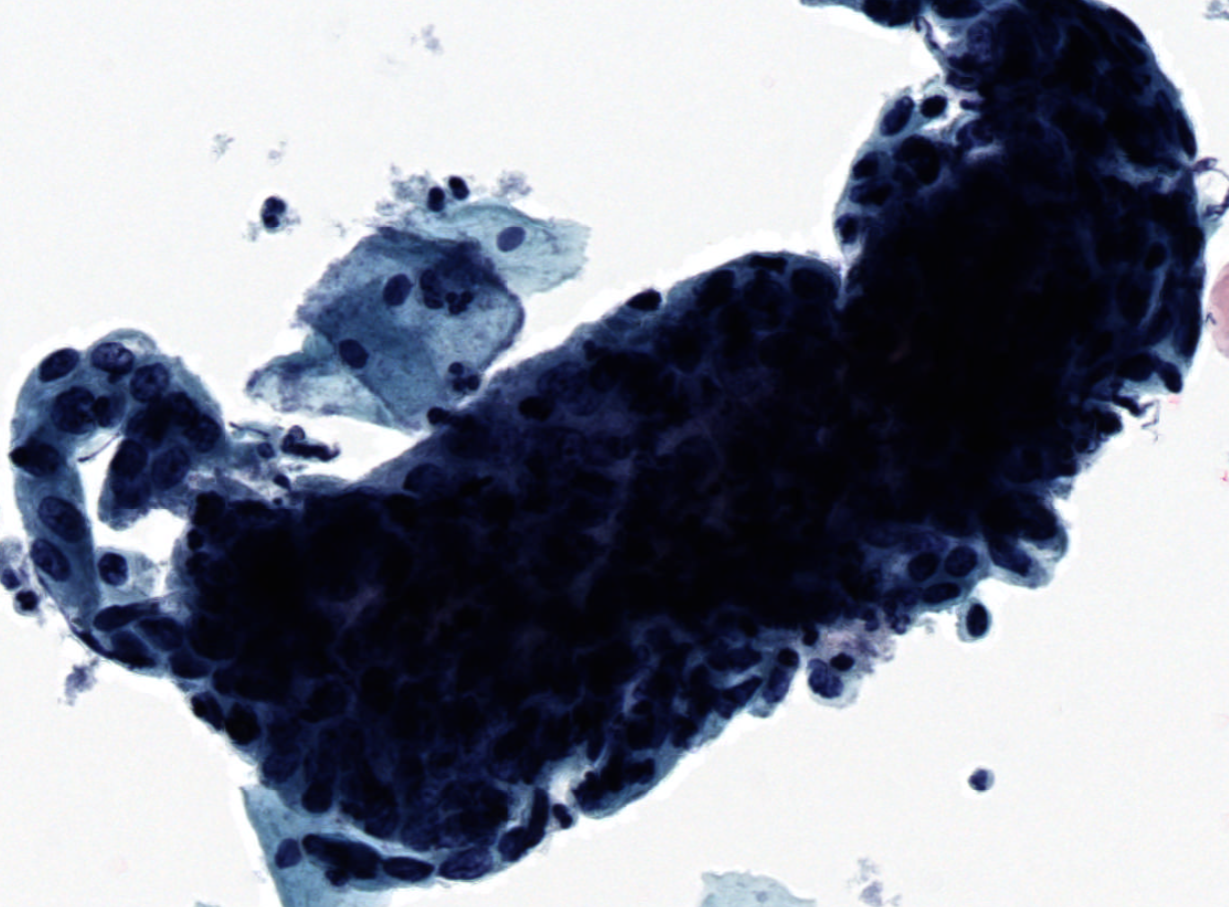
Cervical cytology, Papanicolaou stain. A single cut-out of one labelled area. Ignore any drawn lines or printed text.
Interpretation: endocervical glandular cell(s).